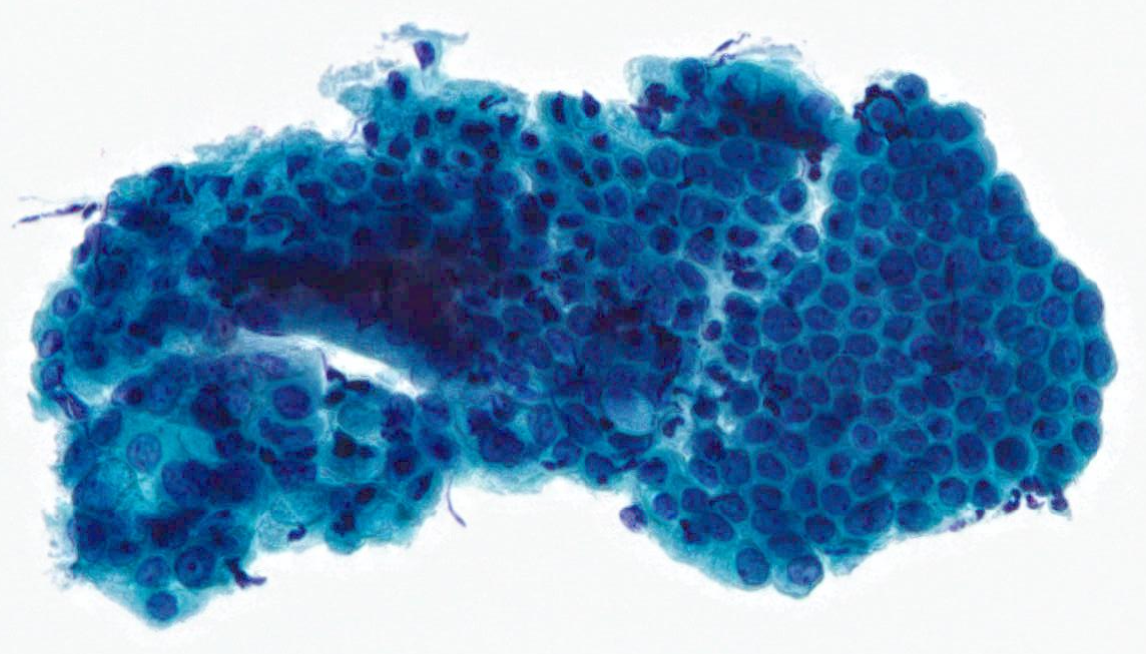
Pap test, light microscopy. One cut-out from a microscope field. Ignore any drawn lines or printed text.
{"finding": "endocervical cell(s)", "category": "normal cellular component"}